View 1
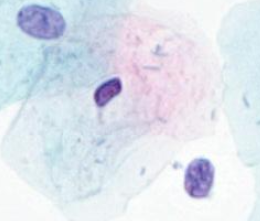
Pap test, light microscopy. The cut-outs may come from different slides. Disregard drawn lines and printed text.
Seen here: superficial squamous cell(s) (category: normal cellular component).
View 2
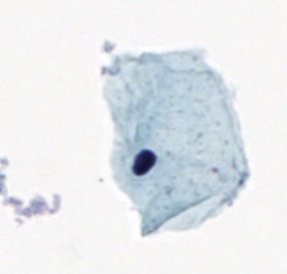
This shows superficial squamous cell(s).
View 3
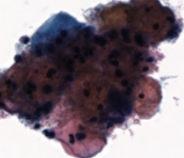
Read as Gardnerella vaginalis (shift in flora suggestive of bacterial vaginosis).